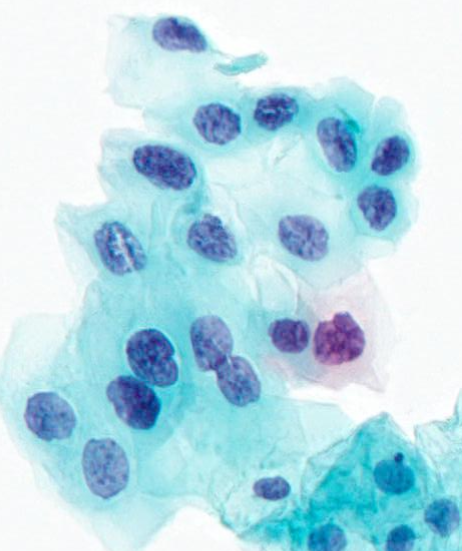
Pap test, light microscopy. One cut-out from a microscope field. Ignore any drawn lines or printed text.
Low-grade squamous intraepithelial lesion (LSIL).